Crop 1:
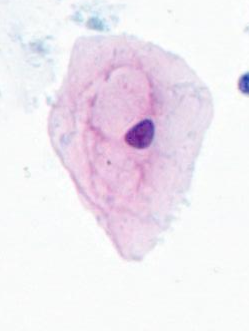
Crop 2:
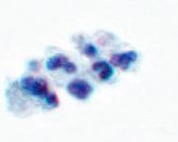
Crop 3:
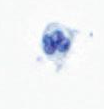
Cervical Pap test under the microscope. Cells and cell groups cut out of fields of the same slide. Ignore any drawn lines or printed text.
Crop 1: superficial squamous cell(s)
Crop 2: neutrophil(s)
Crop 3: neutrophil(s)